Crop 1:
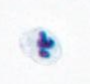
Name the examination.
Papanicolaou-stained cervical cytology.
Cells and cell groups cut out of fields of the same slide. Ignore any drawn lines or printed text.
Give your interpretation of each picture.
This shows polymorphonuclear neutrophil(s).
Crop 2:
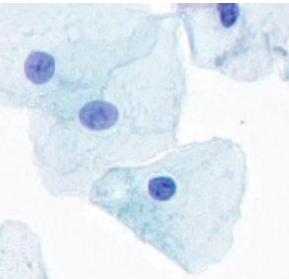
Interpretation: intermediate squamous cell(s).
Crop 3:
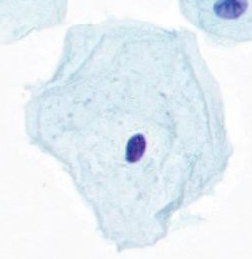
Interpretation: superficial squamous cell(s).
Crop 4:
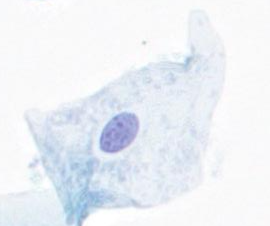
Seen here: intermediate squamous cell(s) (category: normal cellular component).
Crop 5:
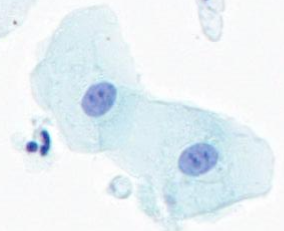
This shows intermediate squamous cell(s).
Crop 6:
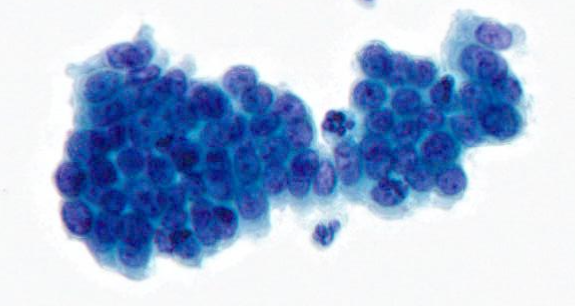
Endocervical cell(s).